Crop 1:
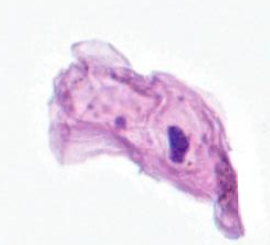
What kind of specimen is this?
Cervical Pap test under the microscope.
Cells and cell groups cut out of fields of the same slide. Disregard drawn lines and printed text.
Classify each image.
ASC-US.
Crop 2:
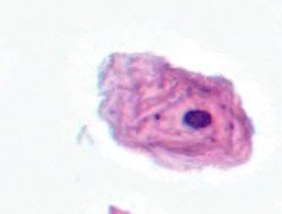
The finding here is superficial squamous cell(s).
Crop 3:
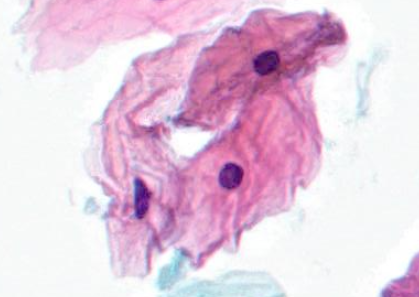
Seen here: superficial squamous cell(s) (category: normal cellular component).
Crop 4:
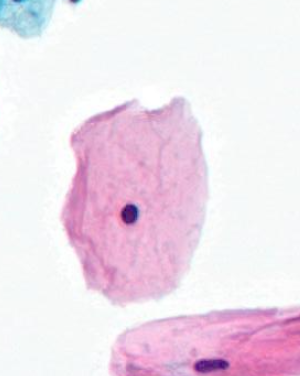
Seen here: superficial squamous cell(s) (category: normal cellular component).
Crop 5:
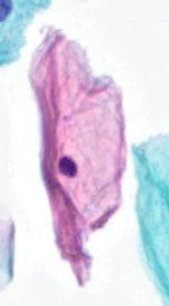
Superficial squamous cell(s).